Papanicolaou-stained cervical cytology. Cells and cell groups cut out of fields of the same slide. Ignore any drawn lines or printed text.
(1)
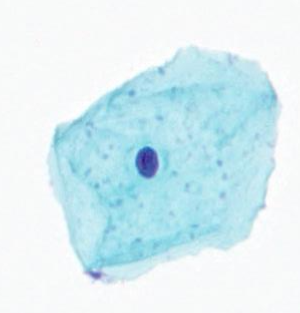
Intermediate squamous cell(s). Category: normal cellular component.
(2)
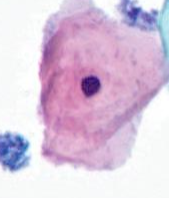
Superficial squamous cell(s).
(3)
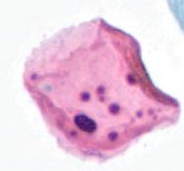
Interpretation: superficial squamous cell(s).
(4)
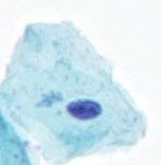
Read as intermediate squamous cell(s).
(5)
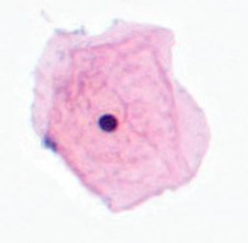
Seen here: superficial squamous cell(s) (category: normal cellular component).
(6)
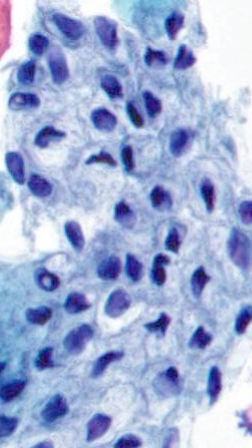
This shows endocervical glandular cell(s).
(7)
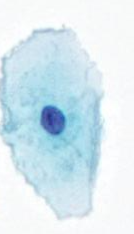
The finding here is intermediate squamous cell(s).
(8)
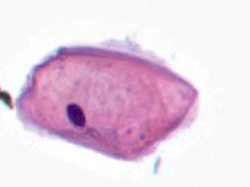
Interpretation: superficial squamous cell(s).